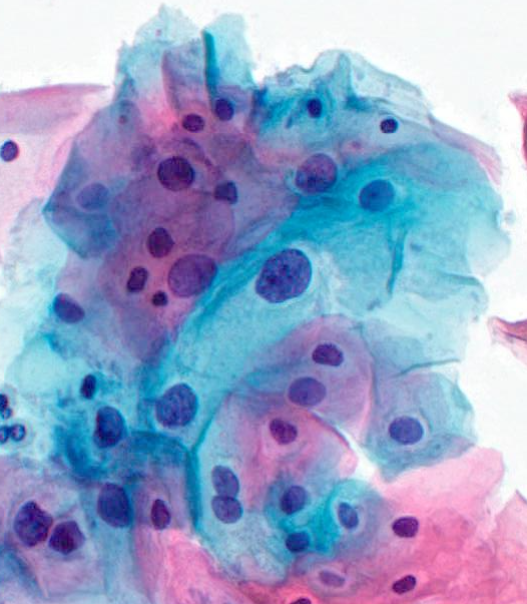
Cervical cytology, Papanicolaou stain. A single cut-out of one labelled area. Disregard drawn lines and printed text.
Finding: atypical squamous cells of undetermined significance (ASC-US)
Category: epithelial cell abnormality, squamous